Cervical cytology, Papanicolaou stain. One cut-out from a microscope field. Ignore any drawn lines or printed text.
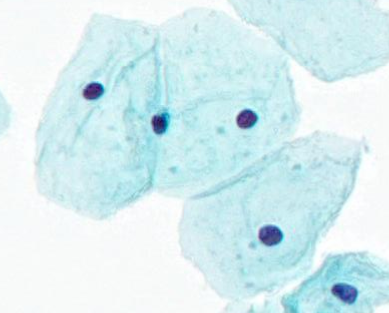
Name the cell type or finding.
Superficial squamous cell(s). Category: normal cellular component.